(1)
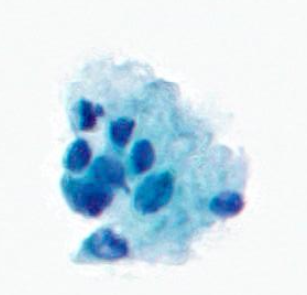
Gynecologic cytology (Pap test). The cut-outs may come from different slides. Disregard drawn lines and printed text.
Seen here: endocervical glandular cell(s) (category: normal cellular component).
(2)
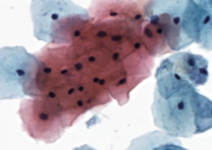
Read as superficial squamous cell(s).
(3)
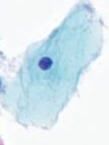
Interpretation: intermediate squamous cell(s).
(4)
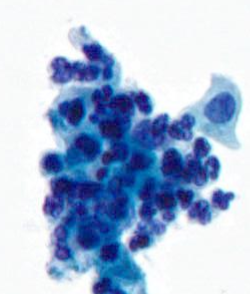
The finding here is polymorphonuclear neutrophil(s).
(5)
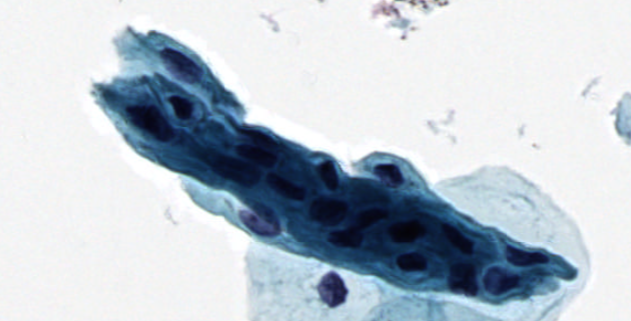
Read as squamous metaplasia.